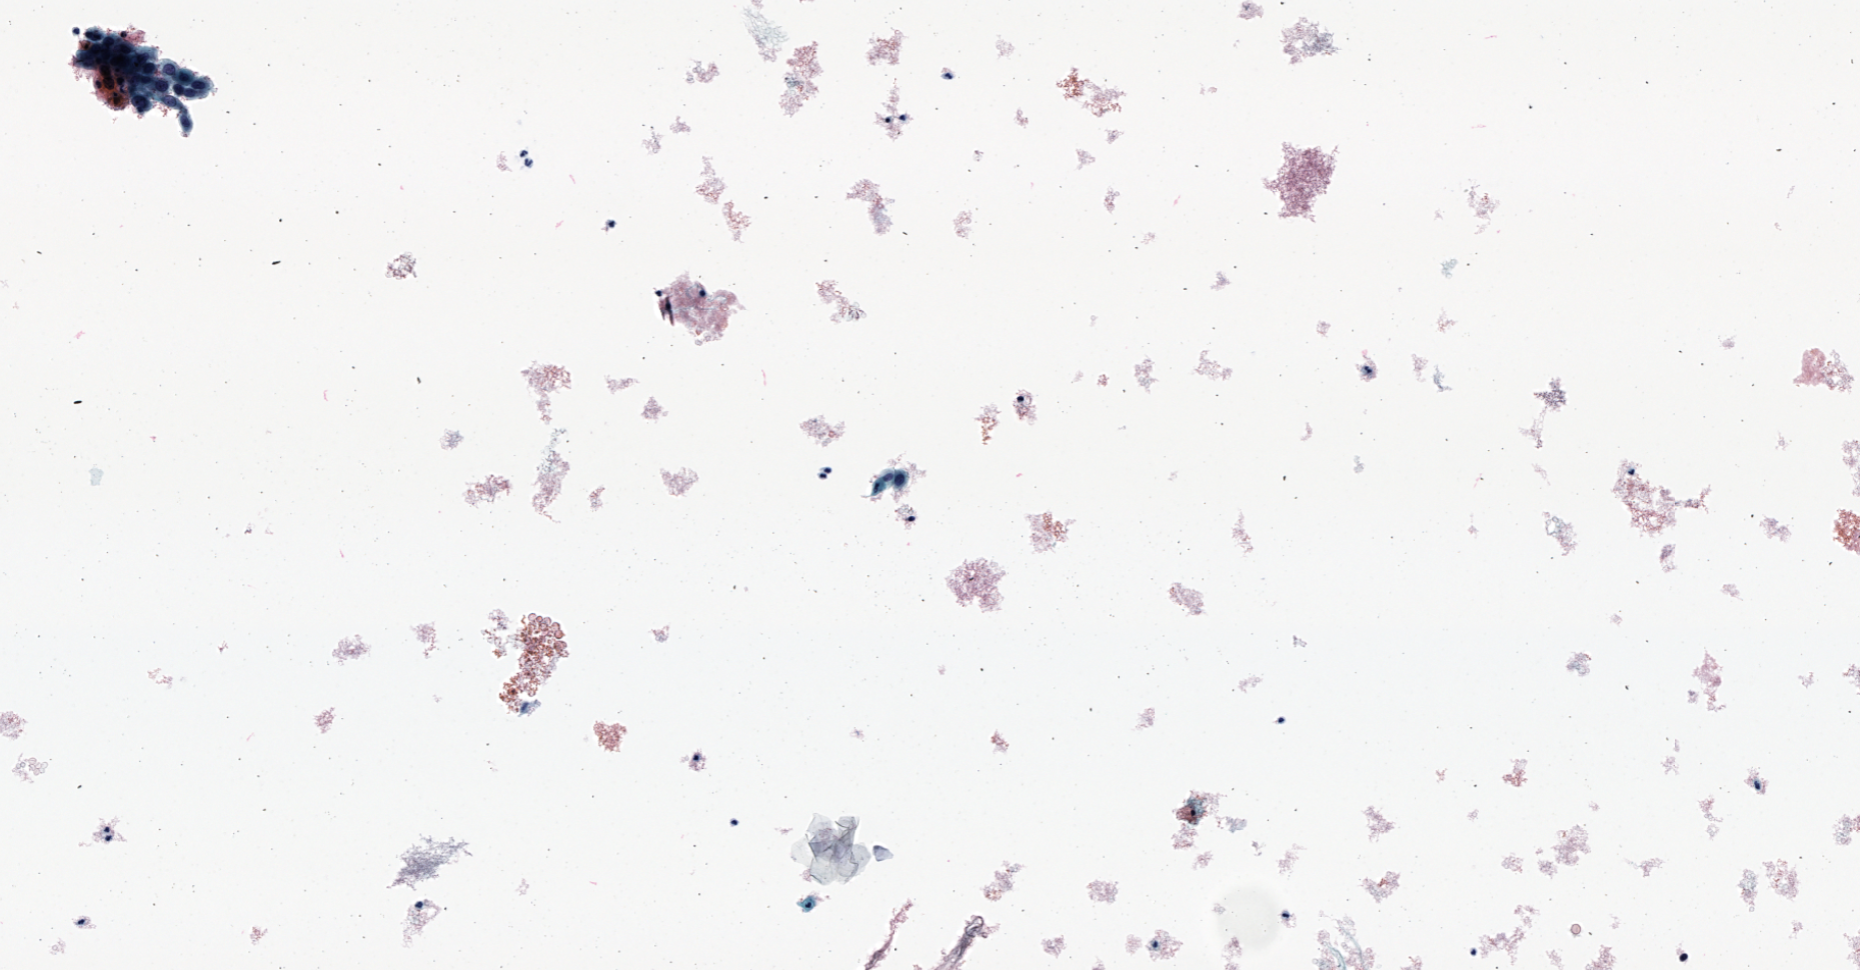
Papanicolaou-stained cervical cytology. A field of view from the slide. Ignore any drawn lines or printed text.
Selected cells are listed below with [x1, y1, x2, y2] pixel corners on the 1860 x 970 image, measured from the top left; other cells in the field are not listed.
- [698, 798, 769, 856]: neutrophil(s)
- [873, 92, 921, 151]: neutrophil(s)